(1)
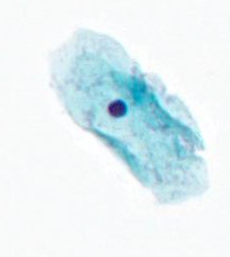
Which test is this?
Gynecologic cytology (Pap test).
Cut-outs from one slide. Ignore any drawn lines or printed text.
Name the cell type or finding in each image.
The finding here is superficial squamous cell(s).
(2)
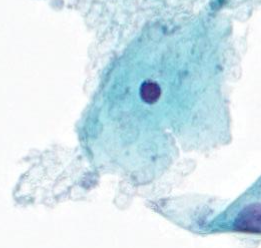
The finding here is superficial squamous cell(s).
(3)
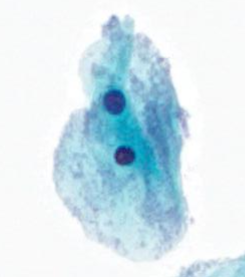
The finding here is intermediate squamous cell(s).
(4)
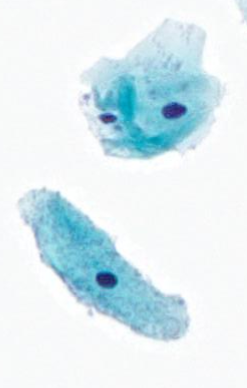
This shows superficial squamous cell(s).
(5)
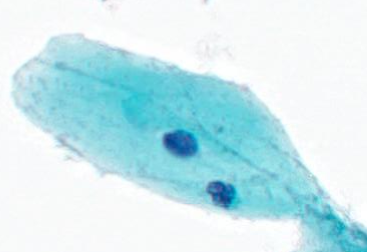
Intermediate squamous cell(s).